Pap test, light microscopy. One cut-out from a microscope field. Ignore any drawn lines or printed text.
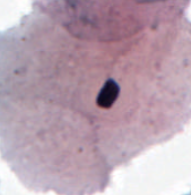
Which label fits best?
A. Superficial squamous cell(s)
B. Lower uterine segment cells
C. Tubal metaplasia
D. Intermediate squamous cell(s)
A. Superficial squamous cell(s)